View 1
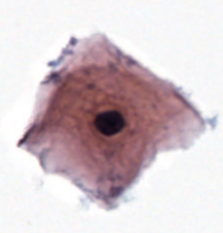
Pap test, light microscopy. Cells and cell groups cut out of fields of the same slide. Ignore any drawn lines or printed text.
Finding: superficial squamous cell(s)
Category: normal cellular component
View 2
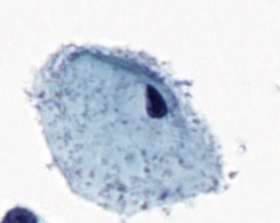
Finding: superficial squamous cell(s)
Category: normal cellular component
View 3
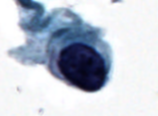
Finding: high-grade squamous intraepithelial lesion (HSIL)
Category: epithelial cell abnormality, squamous
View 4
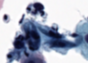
Finding: endocervical cell(s)
Category: normal cellular component